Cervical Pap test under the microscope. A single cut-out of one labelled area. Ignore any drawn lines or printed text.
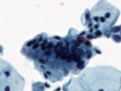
Seen here: endocervical glandular cell(s) (category: normal cellular component).